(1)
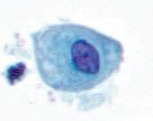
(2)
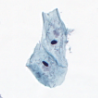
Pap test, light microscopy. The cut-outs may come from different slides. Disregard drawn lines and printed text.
Image 1: squamous metaplasia
Image 2: superficial squamous cell(s)